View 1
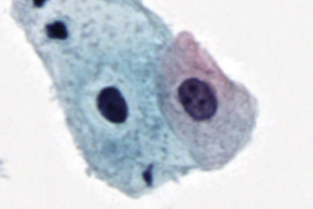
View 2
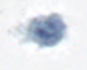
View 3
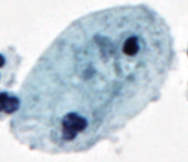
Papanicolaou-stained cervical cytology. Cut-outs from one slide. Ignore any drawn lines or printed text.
View 1: ASC-US
View 2: Trichomonas vaginalis
View 3: superficial squamous cell(s)